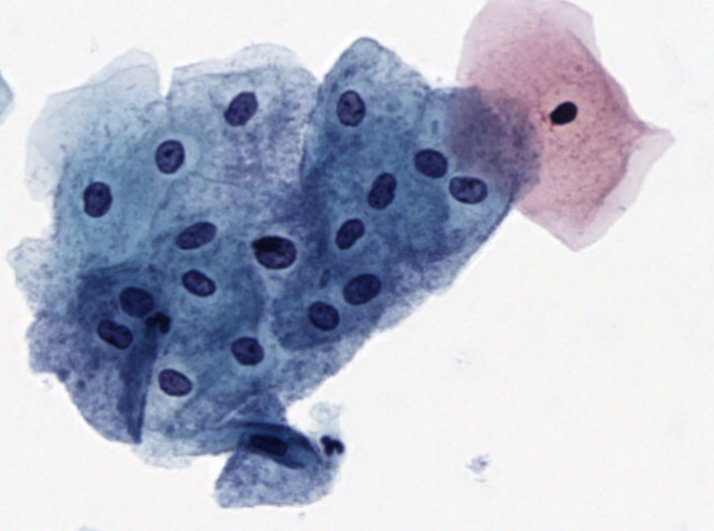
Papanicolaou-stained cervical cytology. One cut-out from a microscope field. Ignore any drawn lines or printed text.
Finding: intermediate squamous cell(s)
Category: normal cellular component